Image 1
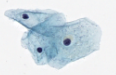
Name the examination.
Pap test, light microscopy.
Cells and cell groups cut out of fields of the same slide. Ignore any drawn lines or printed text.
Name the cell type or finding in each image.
Interpretation: superficial squamous cell(s).
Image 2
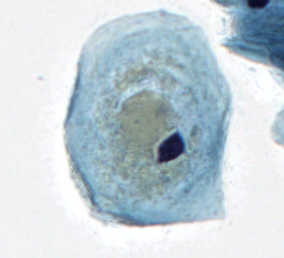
Interpretation: superficial squamous cell(s).
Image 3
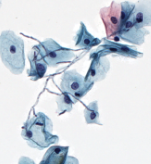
Seen here: fungal organisms morphologically consistent with Candida spp. (category: organism).
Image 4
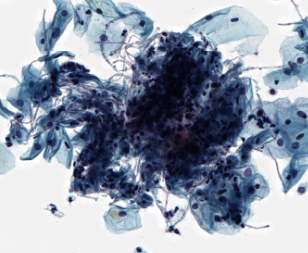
Seen here: fungal organisms morphologically consistent with Candida spp. (category: organism).
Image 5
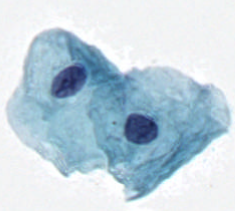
Intermediate squamous cell(s).